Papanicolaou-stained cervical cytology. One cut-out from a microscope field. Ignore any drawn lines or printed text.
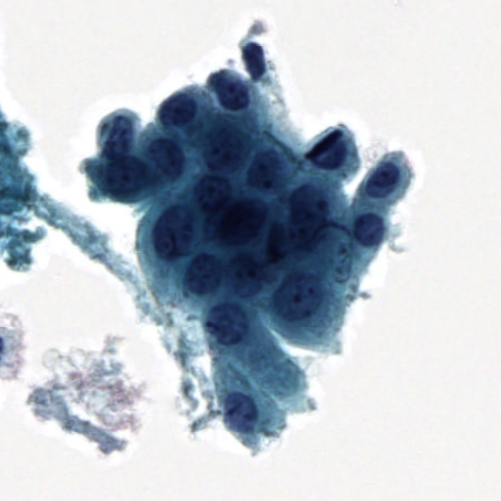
This shows endocervical cell(s).